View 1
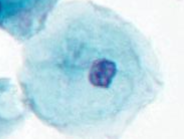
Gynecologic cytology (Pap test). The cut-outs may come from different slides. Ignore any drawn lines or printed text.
Intermediate squamous cell(s). Category: normal cellular component.
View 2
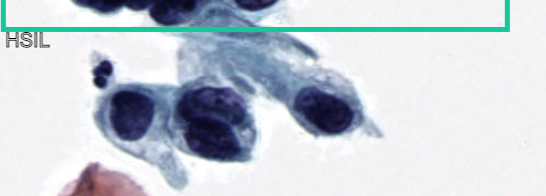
This shows HSIL.
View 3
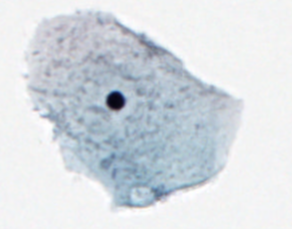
The finding here is superficial squamous cell(s).
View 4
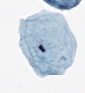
The finding here is intermediate squamous cell(s).
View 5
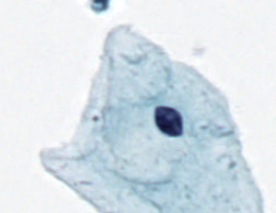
Read as intermediate squamous cell(s).
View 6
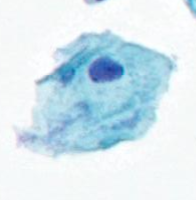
Intermediate squamous cell(s). Category: normal cellular component.